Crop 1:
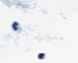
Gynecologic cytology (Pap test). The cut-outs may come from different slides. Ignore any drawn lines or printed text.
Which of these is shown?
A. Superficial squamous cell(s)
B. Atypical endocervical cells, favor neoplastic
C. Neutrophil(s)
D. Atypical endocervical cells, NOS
C. Neutrophil(s)
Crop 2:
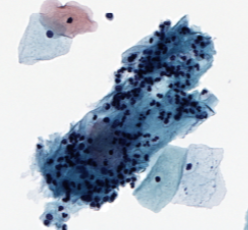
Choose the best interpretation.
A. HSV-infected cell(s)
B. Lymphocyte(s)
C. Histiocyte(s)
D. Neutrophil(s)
D. Neutrophil(s)